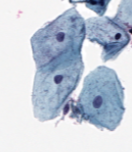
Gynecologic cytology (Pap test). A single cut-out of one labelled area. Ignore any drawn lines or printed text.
{"finding": "intermediate squamous cell(s)", "category": "normal cellular component"}